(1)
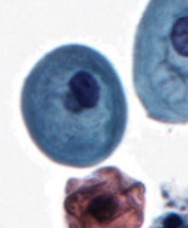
Cervical Pap test under the microscope.
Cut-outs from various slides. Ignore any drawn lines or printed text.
Read as squamous metaplasia.
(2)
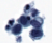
Interpretation: atypical squamous cells, cannot exclude HSIL (ASC-H).
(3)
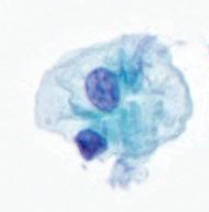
Intermediate squamous cell(s).
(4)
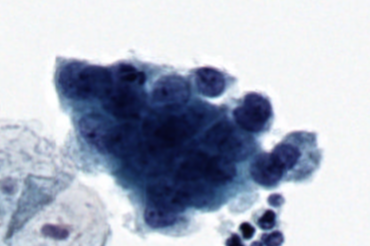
This shows endocervical glandular cell(s).
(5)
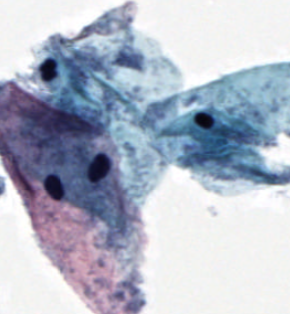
Seen here: Gardnerella vaginalis (shift in flora suggestive of bacterial vaginosis) (category: organism).
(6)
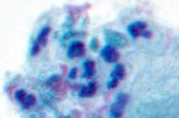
The finding here is polymorphonuclear neutrophil(s).
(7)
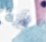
Trichomonas vaginalis.
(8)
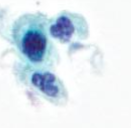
Polymorphonuclear neutrophil(s).